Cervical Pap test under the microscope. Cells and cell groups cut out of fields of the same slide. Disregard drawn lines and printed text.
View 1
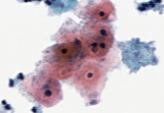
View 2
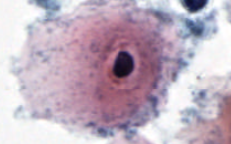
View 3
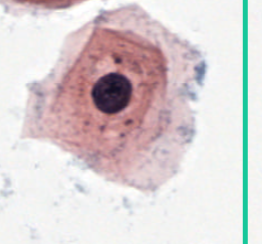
View 1: Gardnerella vaginalis
View 2: Gardnerella vaginalis
View 3: keratotic change